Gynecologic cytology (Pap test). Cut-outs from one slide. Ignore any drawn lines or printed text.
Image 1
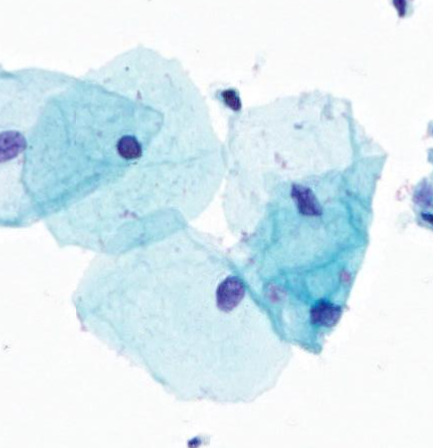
Intermediate squamous cell(s). Category: normal cellular component.
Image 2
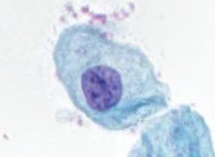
Low-grade squamous intraepithelial lesion (LSIL). Category: epithelial cell abnormality, squamous.
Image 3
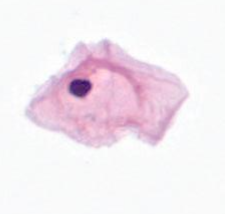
Interpretation: superficial squamous cell(s).
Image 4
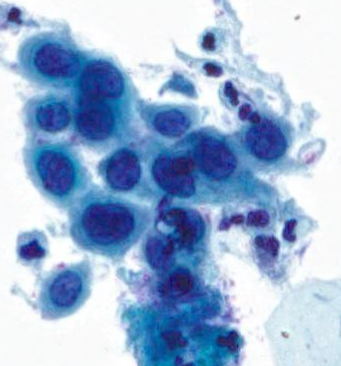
Read as HSIL.